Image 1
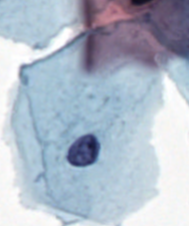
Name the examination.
Pap test, light microscopy.
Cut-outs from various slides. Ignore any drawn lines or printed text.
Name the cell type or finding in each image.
Seen here: intermediate squamous cell(s) (category: normal cellular component).
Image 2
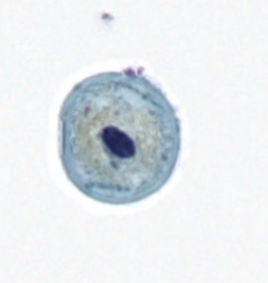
This shows parabasal cell(s).
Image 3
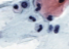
The finding here is neutrophil(s).
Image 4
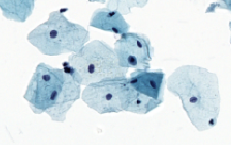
Intermediate squamous cell(s). Category: normal cellular component.
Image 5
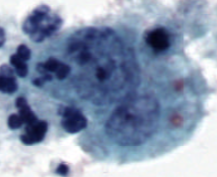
Read as atypical squamous cells of undetermined significance (ASC-US).
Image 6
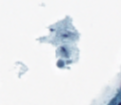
Trichomonas vaginalis. Category: organism.
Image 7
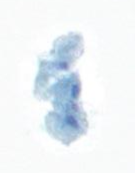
Trichomonas vaginalis.
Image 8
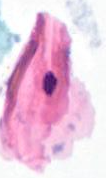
This shows superficial squamous cell(s).